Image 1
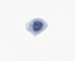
Papanicolaou-stained cervical cytology.
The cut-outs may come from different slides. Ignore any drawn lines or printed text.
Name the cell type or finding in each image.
Interpretation: HSIL.
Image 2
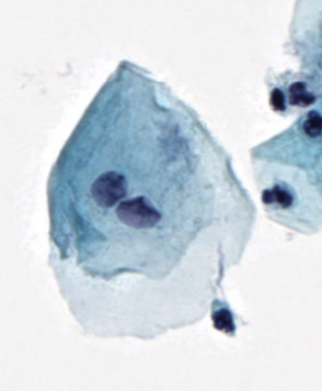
This shows intermediate squamous cell(s).
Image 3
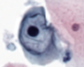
Seen here: atypical squamous cells of undetermined significance (ASC-US) (category: epithelial cell abnormality, squamous).
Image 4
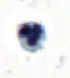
Read as polymorphonuclear neutrophil(s).
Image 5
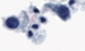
Atypical squamous cells, cannot exclude HSIL (ASC-H).